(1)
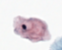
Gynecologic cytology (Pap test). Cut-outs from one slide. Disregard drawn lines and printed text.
{"finding": "superficial squamous cell(s)", "category": "normal cellular component"}
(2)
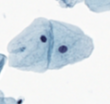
{"finding": "superficial squamous cell(s)", "category": "normal cellular component"}
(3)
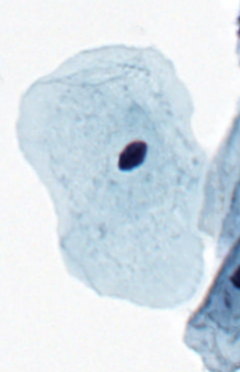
{"finding": "superficial squamous cell(s)", "category": "normal cellular component"}